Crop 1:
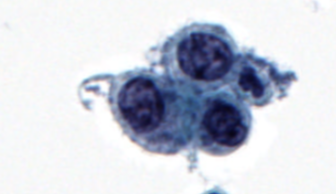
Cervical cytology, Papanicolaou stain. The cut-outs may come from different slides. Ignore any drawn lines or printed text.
Read as HSIL.
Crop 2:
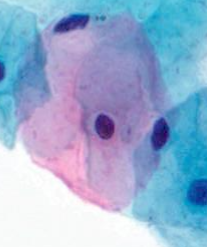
This shows superficial squamous cell(s).
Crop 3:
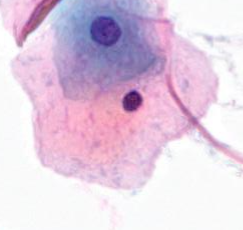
Superficial squamous cell(s). Category: normal cellular component.
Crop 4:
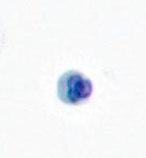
Neutrophil(s).
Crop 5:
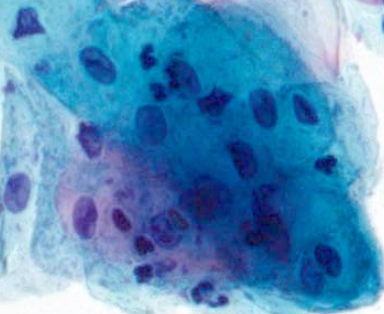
Interpretation: squamous metaplasia.